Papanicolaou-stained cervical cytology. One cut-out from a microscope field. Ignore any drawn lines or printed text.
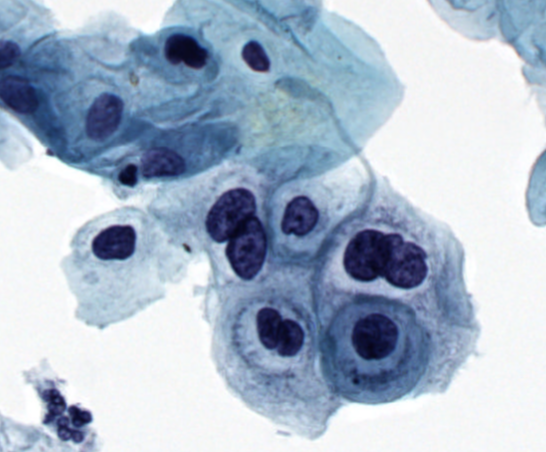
Interpretation: low-grade squamous intraepithelial lesion (LSIL).